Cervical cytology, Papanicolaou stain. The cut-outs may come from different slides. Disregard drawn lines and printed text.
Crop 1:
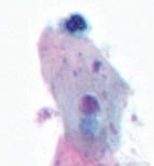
Finding: superficial squamous cell(s)
Category: normal cellular component
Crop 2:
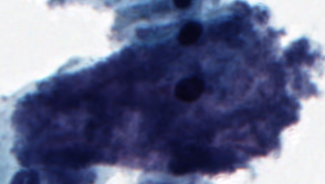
Finding: Gardnerella vaginalis
Category: organism
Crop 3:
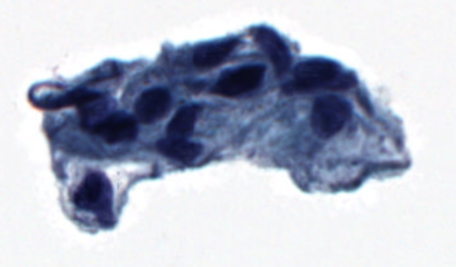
Finding: atypical squamous cells of undetermined significance (ASC-US)
Category: epithelial cell abnormality, squamous
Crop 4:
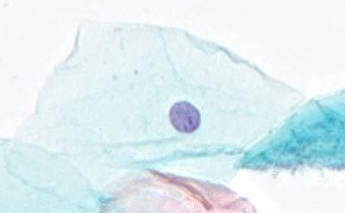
Finding: intermediate squamous cell(s)
Category: normal cellular component
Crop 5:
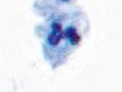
Finding: polymorphonuclear neutrophil(s)
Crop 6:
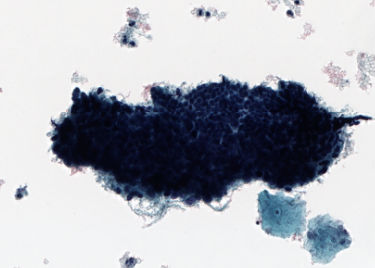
Finding: atypical glandular cells, not otherwise specified (AGC-NOS)
Category: epithelial cell abnormality, glandular
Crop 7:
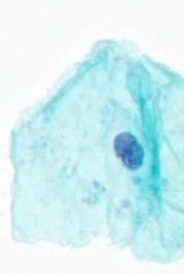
Finding: intermediate squamous cell(s)
Category: normal cellular component
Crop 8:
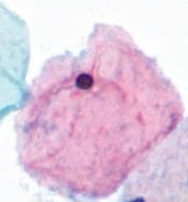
Finding: superficial squamous cell(s)
Category: normal cellular component